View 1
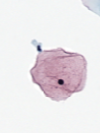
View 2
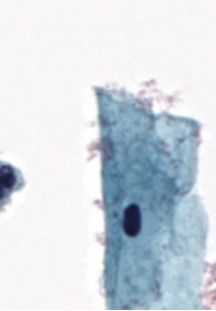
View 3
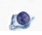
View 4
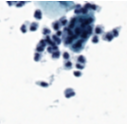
Pap test, light microscopy.
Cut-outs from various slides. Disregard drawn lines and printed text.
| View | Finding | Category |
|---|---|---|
| 1 | superficial squamous cell(s) | normal cellular component |
| 2 | superficial squamous cell(s) | normal cellular component |
| 3 | low-grade squamous intraepithelial lesion (LSIL) | epithelial cell abnormality, squamous |
| 4 | neutrophil(s) | - |